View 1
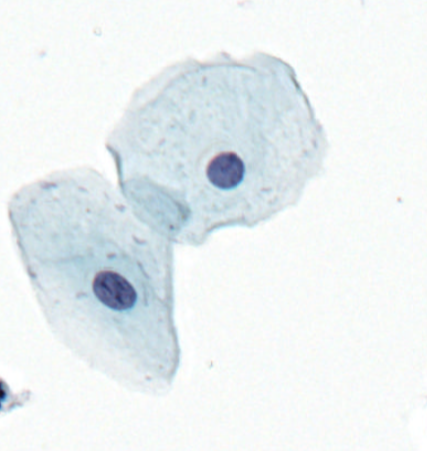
Pap test, light microscopy.
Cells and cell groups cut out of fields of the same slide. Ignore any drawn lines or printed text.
Finding: intermediate squamous cell(s)
Category: normal cellular component
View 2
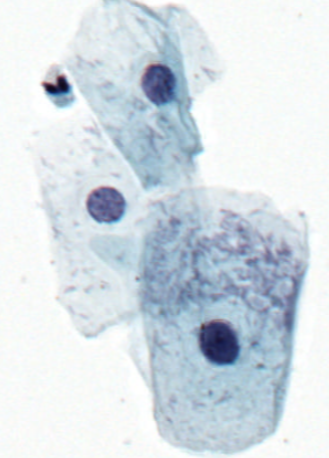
Finding: intermediate squamous cell(s)
Category: normal cellular component
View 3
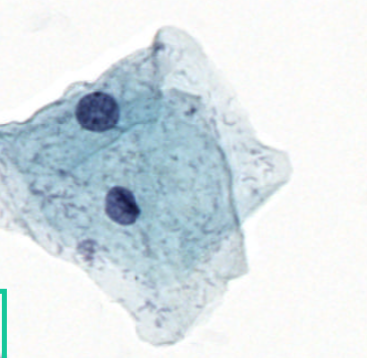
Finding: intermediate squamous cell(s)
Category: normal cellular component
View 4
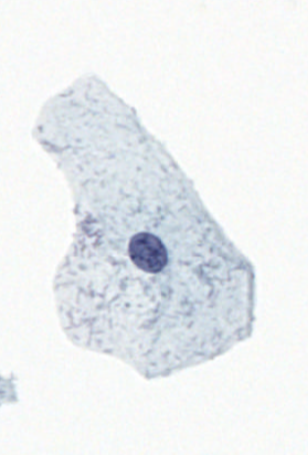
Finding: intermediate squamous cell(s)
Category: normal cellular component